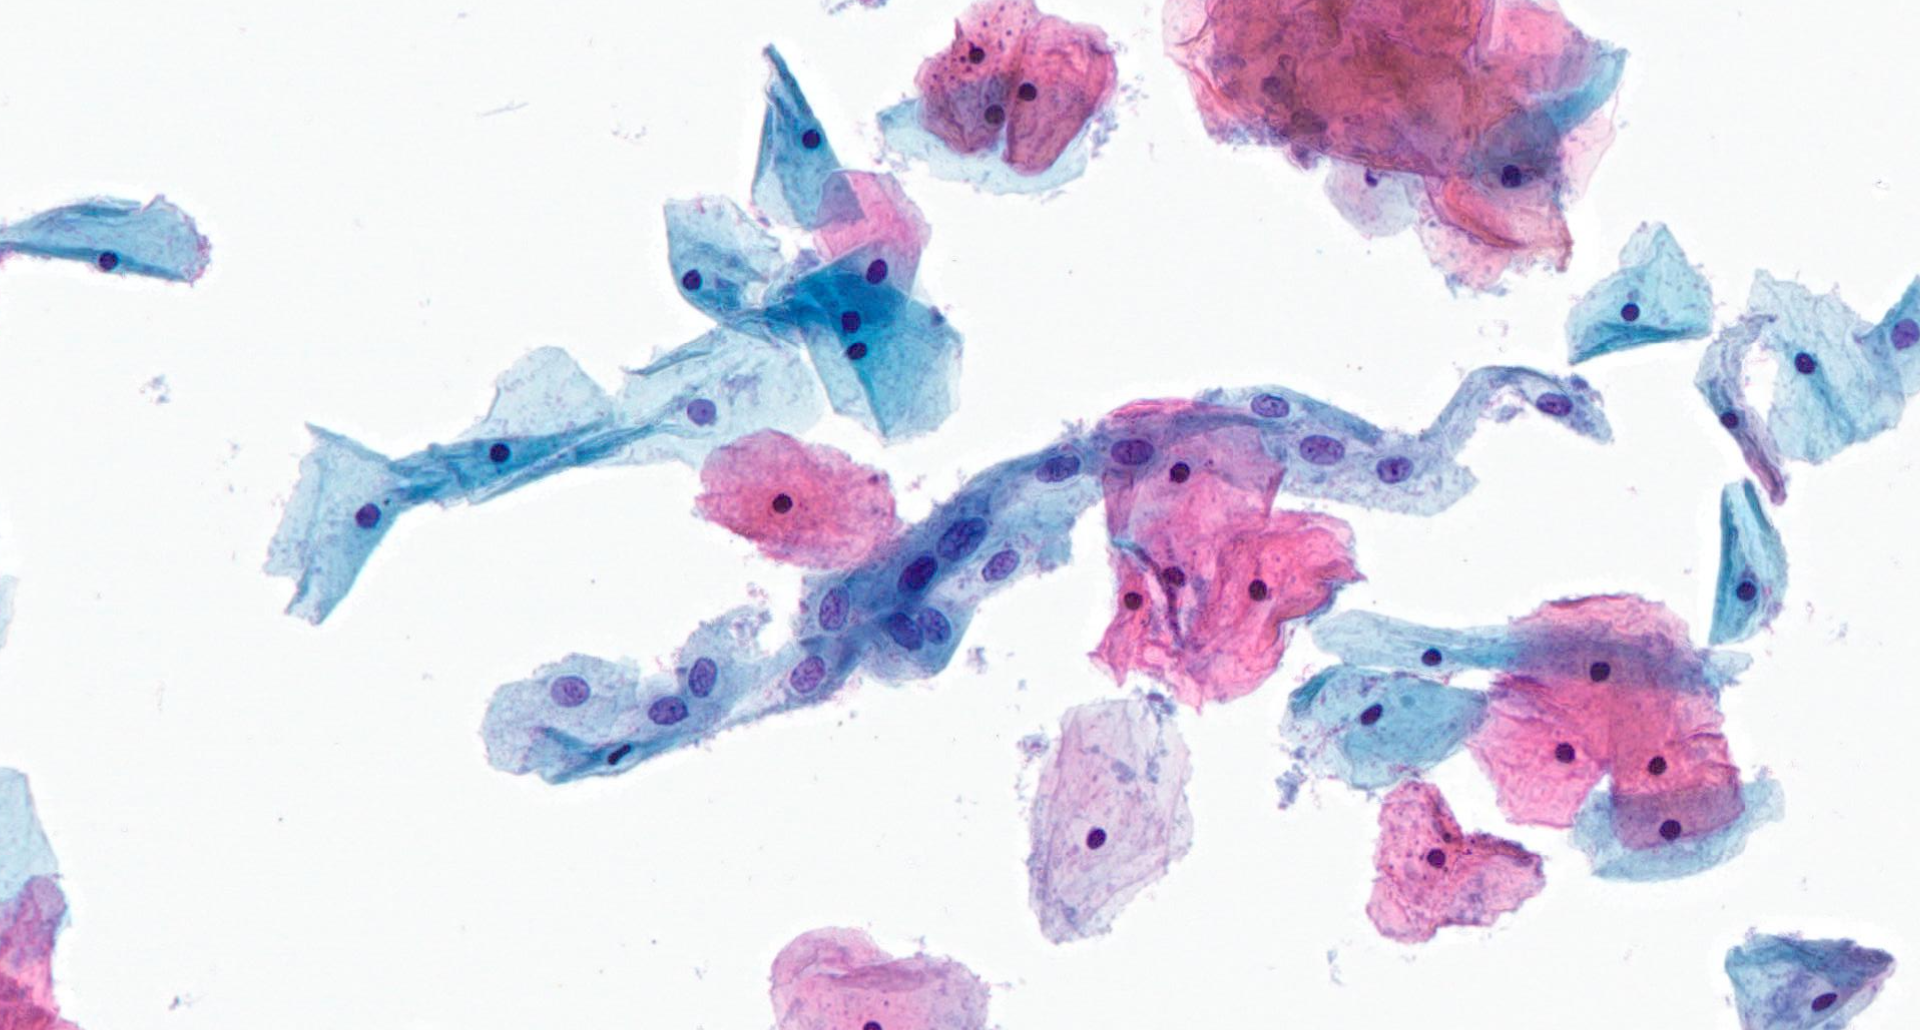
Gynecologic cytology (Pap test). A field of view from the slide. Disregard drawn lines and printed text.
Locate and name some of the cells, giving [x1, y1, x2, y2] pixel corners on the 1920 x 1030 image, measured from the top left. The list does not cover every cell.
Squamous metaplasia at [471, 582, 776, 817]
Superficial squamous cell(s) at [667, 428, 925, 582]
Superficial squamous cell(s) at [1011, 668, 1233, 979]
Squamous metaplasia at [1204, 352, 1488, 540]
Superficial squamous cell(s) at [1357, 770, 1564, 968]
Squamous metaplasia at [1460, 319, 1639, 476]